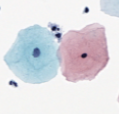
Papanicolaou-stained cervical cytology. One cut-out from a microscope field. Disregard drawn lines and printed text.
Interpretation: superficial squamous cell(s).